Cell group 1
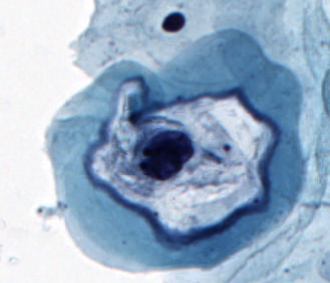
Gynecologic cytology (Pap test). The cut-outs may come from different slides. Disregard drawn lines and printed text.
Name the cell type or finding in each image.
Interpretation: low-grade squamous intraepithelial lesion (LSIL).
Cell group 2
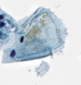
The finding here is intermediate squamous cell(s).
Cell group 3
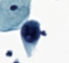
Seen here: atypical glandular cells, favor neoplastic (AGC-FN) (category: epithelial cell abnormality, glandular).
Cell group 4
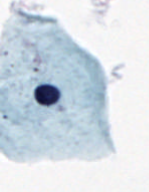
The finding here is intermediate squamous cell(s).
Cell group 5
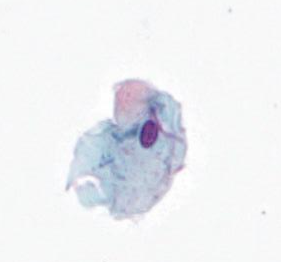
Seen here: intermediate squamous cell(s) (category: normal cellular component).